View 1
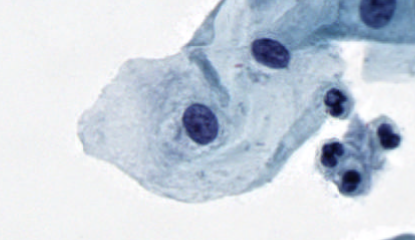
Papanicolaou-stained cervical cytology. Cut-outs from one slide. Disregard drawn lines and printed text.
Read as intermediate squamous cell(s).
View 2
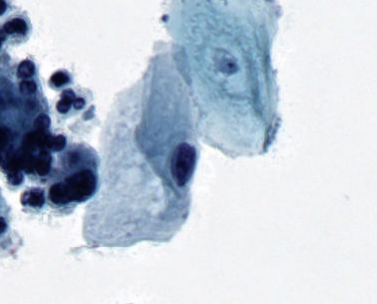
Seen here: intermediate squamous cell(s) (category: normal cellular component).
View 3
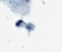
This shows Trichomonas vaginalis.
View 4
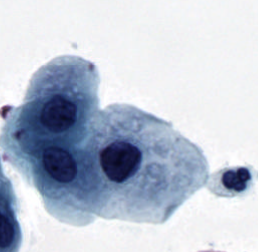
Squamous metaplasia.
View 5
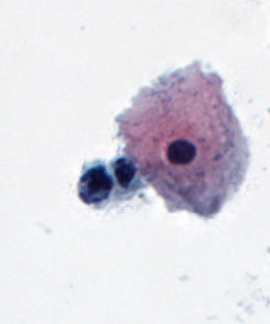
Interpretation: superficial squamous cell(s).
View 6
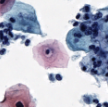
Squamous cell(s) with a perinuclear halo.